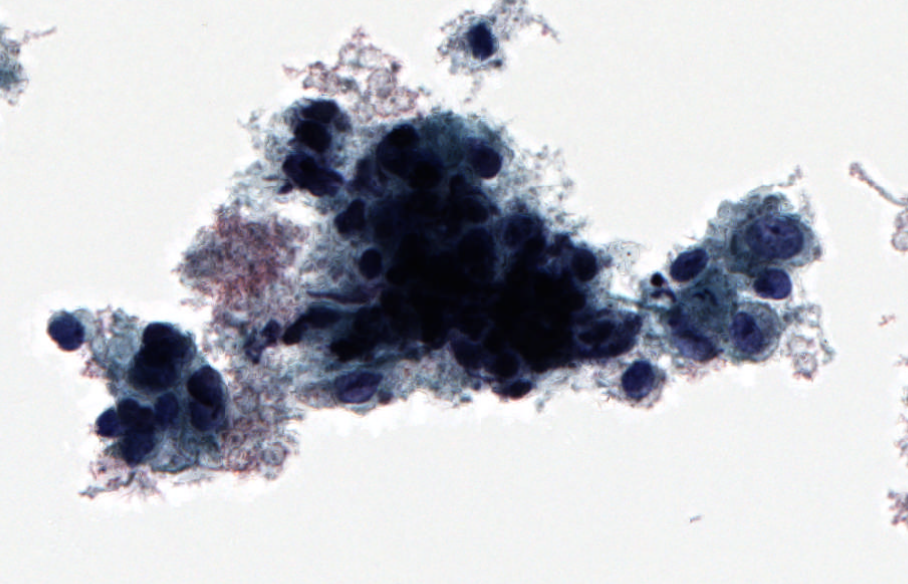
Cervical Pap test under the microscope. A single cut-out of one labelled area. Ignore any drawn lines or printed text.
Finding: high-grade squamous intraepithelial lesion (HSIL)
Category: epithelial cell abnormality, squamous